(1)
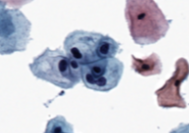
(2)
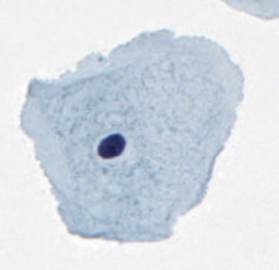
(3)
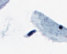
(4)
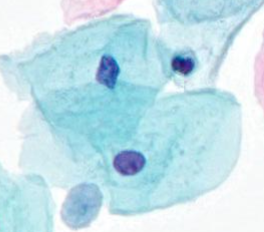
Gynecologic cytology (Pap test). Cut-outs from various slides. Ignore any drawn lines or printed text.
Image 1: low-grade squamous intraepithelial lesion (LSIL)
Image 2: superficial squamous cell(s)
Image 3: neutrophil(s)
Image 4: intermediate squamous cell(s)